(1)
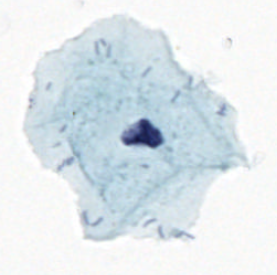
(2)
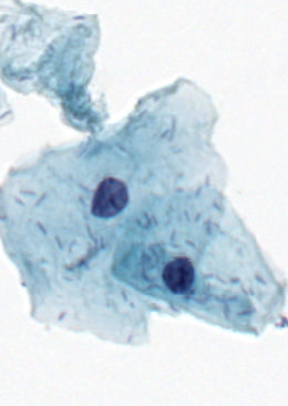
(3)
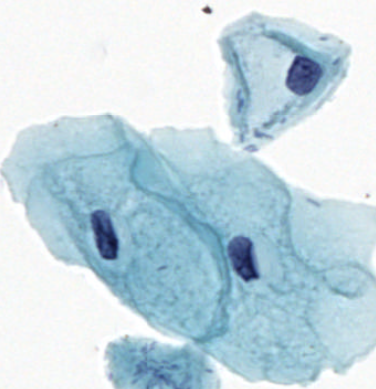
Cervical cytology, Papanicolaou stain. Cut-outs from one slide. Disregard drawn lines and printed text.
Image 1: superficial squamous cell(s)
Image 2: intermediate squamous cell(s)
Image 3: intermediate squamous cell(s)